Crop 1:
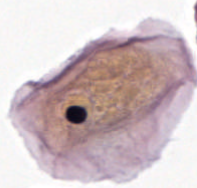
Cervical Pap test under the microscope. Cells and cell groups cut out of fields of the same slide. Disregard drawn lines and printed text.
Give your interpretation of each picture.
Superficial squamous cell(s). Category: normal cellular component.
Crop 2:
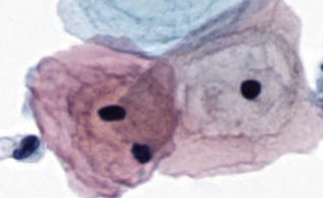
Read as superficial squamous cell(s).
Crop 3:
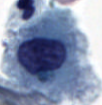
The finding here is HSIL.
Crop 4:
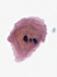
Read as superficial squamous cell(s).
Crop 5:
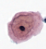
Superficial squamous cell(s). Category: normal cellular component.
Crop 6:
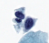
Interpretation: HSIL.
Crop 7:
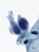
The finding here is HSIL.
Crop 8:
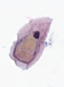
The finding here is superficial squamous cell(s).